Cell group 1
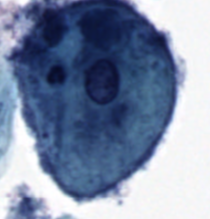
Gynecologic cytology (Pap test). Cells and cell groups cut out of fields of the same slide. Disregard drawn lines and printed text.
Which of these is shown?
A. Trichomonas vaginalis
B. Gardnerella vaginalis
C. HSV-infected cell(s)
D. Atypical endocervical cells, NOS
B. Gardnerella vaginalis
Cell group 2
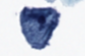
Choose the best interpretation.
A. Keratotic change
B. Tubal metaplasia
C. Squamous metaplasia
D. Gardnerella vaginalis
D. Gardnerella vaginalis
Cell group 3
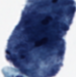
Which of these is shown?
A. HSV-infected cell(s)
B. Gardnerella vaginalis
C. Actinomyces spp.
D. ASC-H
B. Gardnerella vaginalis